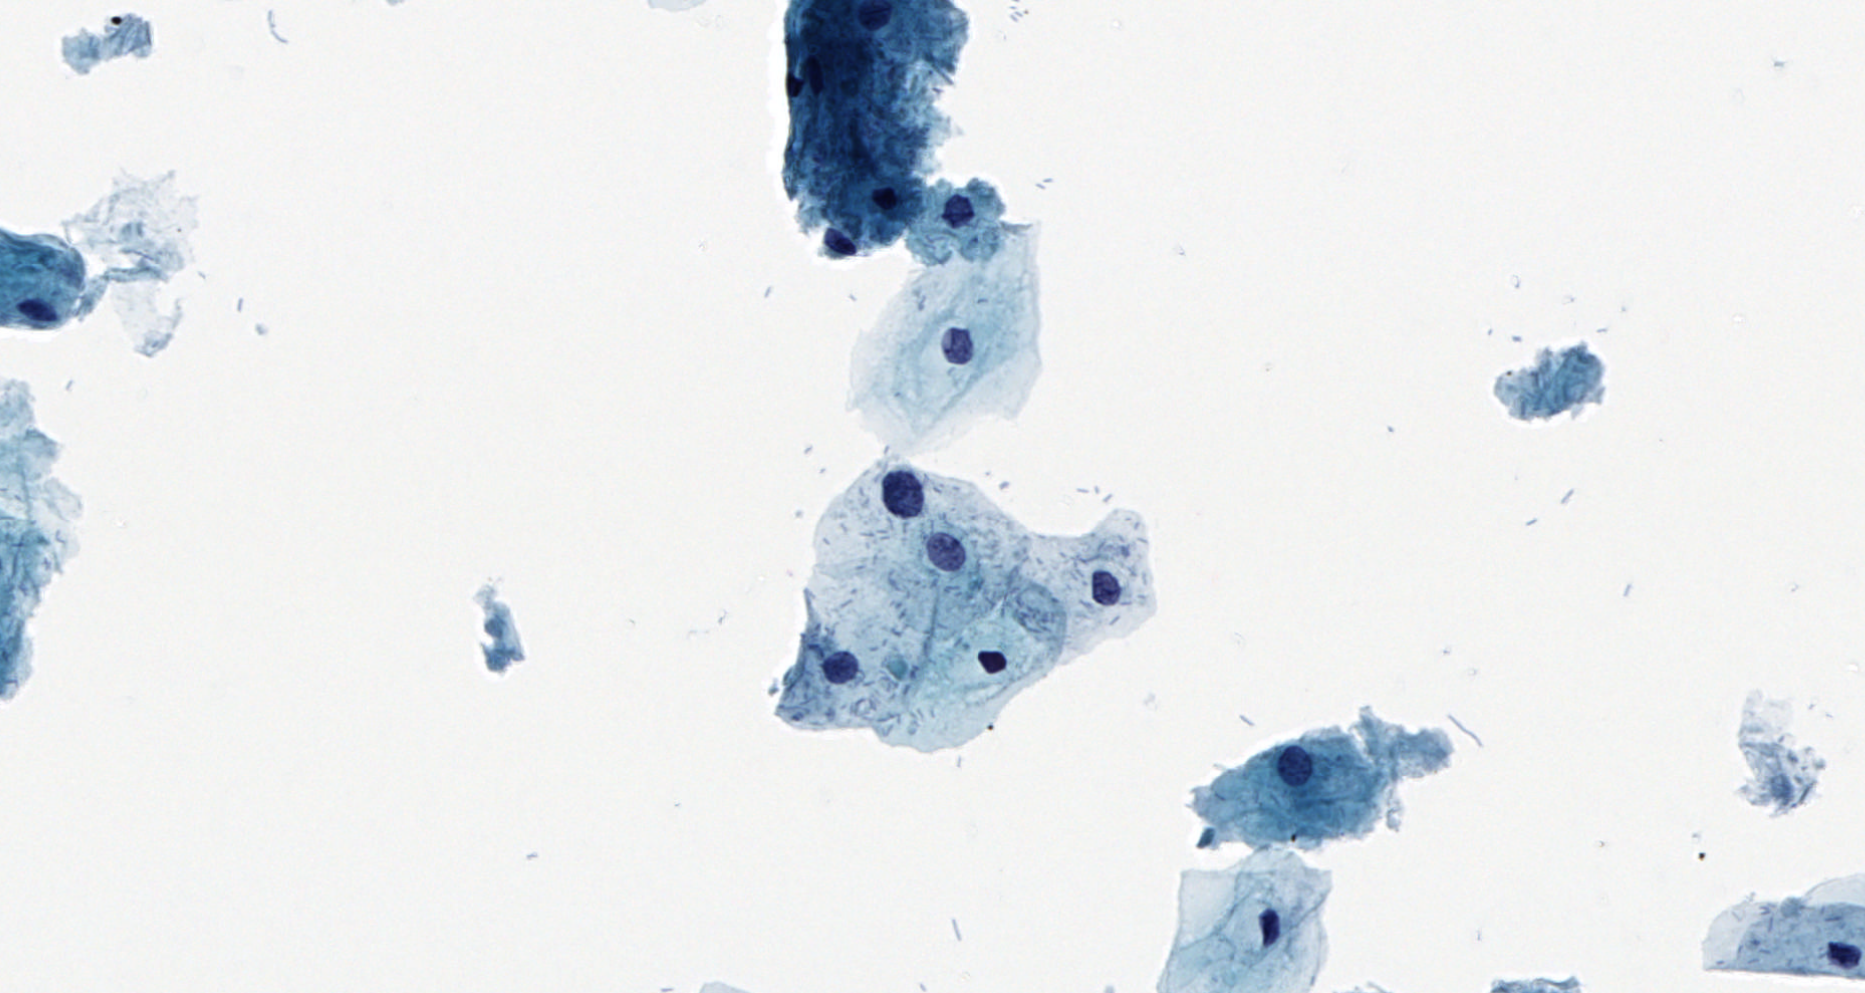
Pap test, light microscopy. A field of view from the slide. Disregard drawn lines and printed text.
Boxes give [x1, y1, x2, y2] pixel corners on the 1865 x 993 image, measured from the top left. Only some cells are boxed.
- [752, 209, 1163, 798]: intermediate squamous cell(s)